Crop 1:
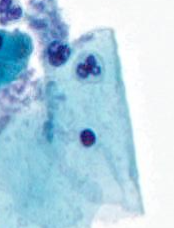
Pap test, light microscopy.
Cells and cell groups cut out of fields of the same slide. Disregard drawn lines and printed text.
Finding: superficial squamous cell(s)
Category: normal cellular component
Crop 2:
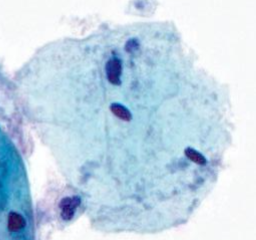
Finding: superficial squamous cell(s)
Category: normal cellular component
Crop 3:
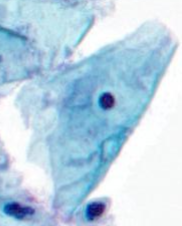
Finding: superficial squamous cell(s)
Category: normal cellular component
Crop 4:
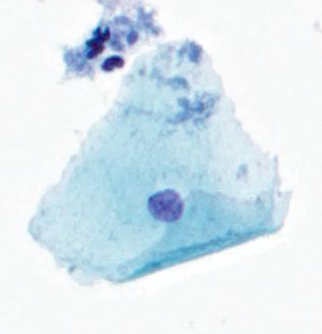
Finding: intermediate squamous cell(s)
Category: normal cellular component